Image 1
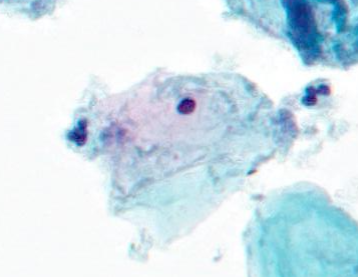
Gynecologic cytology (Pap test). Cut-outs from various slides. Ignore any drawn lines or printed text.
Superficial squamous cell(s). Category: normal cellular component.
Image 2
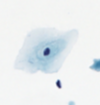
Read as superficial squamous cell(s).
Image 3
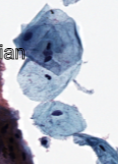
Seen here: intermediate squamous cell(s) (category: normal cellular component).
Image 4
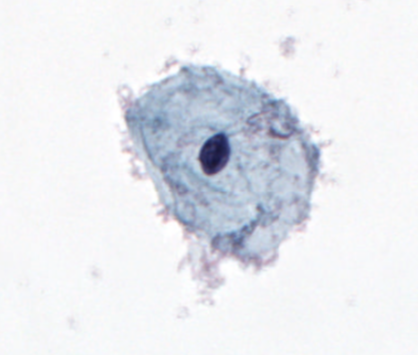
Seen here: intermediate squamous cell(s) (category: normal cellular component).
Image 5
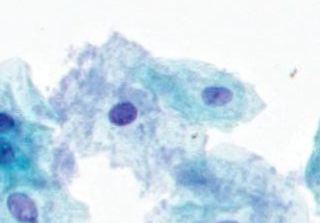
Seen here: shift in flora suggestive of bacterial vaginosis (category: organism).
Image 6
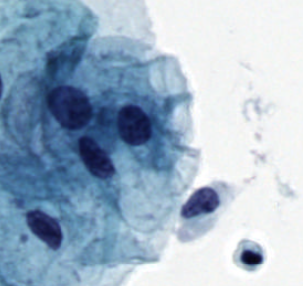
Intermediate squamous cell(s). Category: normal cellular component.